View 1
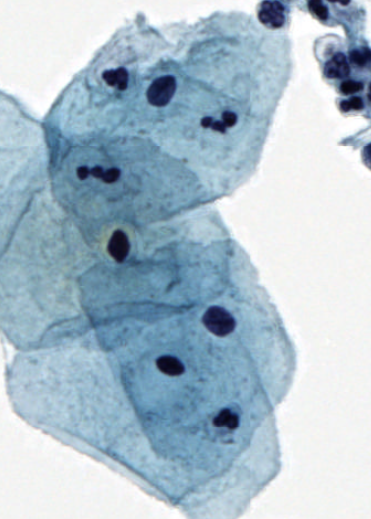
Papanicolaou-stained cervical cytology.
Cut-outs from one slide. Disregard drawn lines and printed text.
Interpretation: intermediate squamous cell(s).
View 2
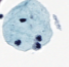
Seen here: intermediate squamous cell(s) (category: normal cellular component).
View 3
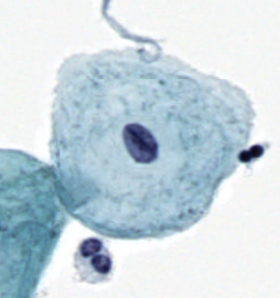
Intermediate squamous cell(s).